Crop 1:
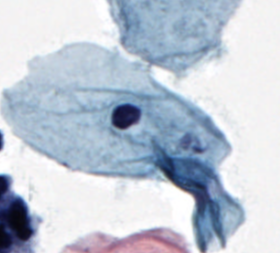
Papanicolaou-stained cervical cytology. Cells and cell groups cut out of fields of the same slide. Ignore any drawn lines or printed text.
Interpretation: superficial squamous cell(s).
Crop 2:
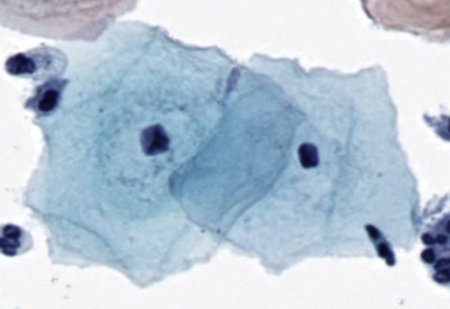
Interpretation: superficial squamous cell(s).
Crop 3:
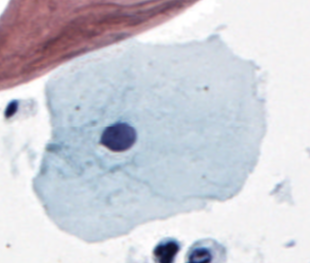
Intermediate squamous cell(s). Category: normal cellular component.